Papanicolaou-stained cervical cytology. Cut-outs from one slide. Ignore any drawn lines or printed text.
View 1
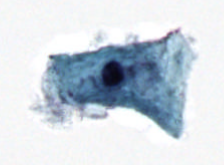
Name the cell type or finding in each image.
Intermediate squamous cell(s). Category: normal cellular component.
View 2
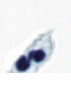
Read as neutrophil(s).
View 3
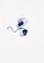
Read as neutrophil(s).
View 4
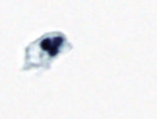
Interpretation: neutrophil(s).
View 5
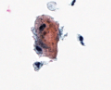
Seen here: keratotic change (category: non-neoplastic finding).